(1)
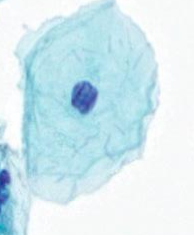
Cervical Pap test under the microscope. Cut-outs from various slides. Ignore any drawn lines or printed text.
Seen here: intermediate squamous cell(s) (category: normal cellular component).
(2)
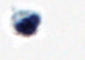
The finding here is polymorphonuclear neutrophil(s).
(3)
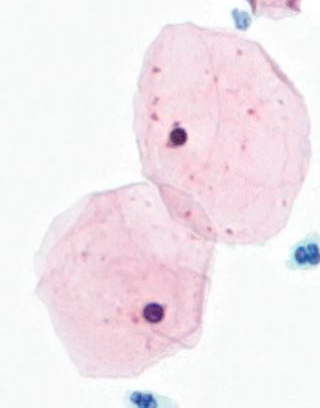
Superficial squamous cell(s).